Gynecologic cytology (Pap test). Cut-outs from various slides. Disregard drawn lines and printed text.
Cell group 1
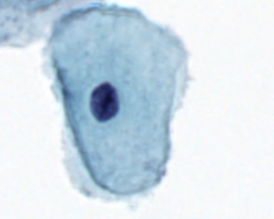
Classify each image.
The finding here is intermediate squamous cell(s).
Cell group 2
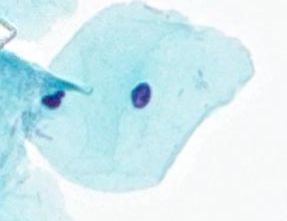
Superficial squamous cell(s).
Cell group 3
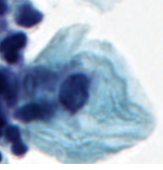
This shows intermediate squamous cell(s).
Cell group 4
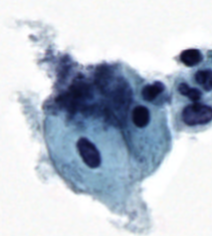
Interpretation: intermediate squamous cell(s).
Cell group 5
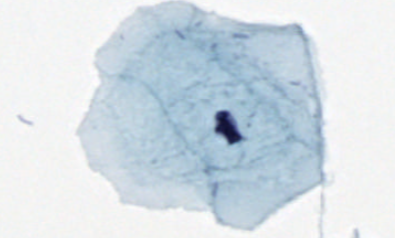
Interpretation: superficial squamous cell(s).
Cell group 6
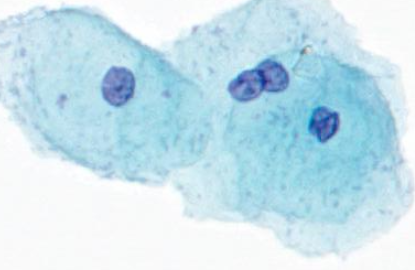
Seen here: Gardnerella vaginalis (shift in flora suggestive of bacterial vaginosis) (category: organism).